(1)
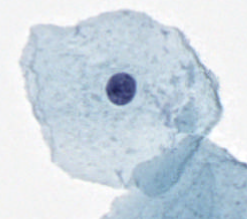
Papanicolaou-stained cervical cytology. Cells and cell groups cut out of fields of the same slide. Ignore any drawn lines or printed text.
Interpretation: intermediate squamous cell(s).
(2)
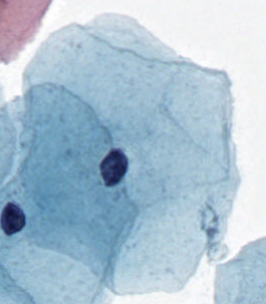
This shows intermediate squamous cell(s).
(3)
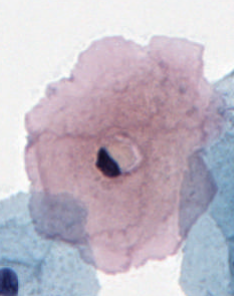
The finding here is superficial squamous cell(s).
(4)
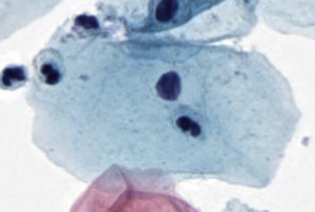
Interpretation: intermediate squamous cell(s).
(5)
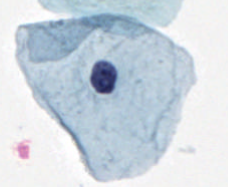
Intermediate squamous cell(s). Category: normal cellular component.
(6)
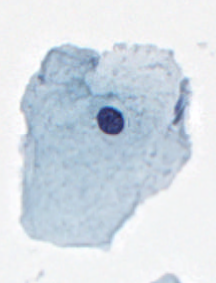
Seen here: intermediate squamous cell(s) (category: normal cellular component).
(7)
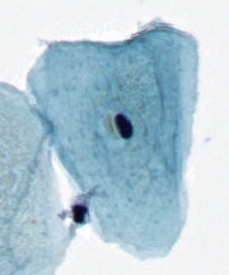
Superficial squamous cell(s).
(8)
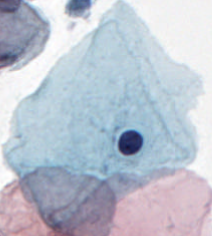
Seen here: intermediate squamous cell(s) (category: normal cellular component).